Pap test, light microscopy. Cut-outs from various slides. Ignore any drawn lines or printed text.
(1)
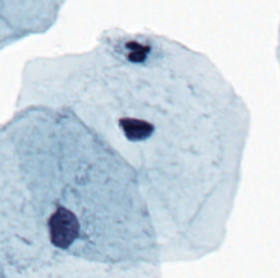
{"finding": "superficial squamous cell(s)", "category": "normal cellular component"}
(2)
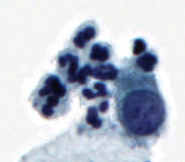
{"finding": "ASC-H", "category": "epithelial cell abnormality, squamous"}
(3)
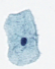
{"finding": "intermediate squamous cell(s)", "category": "normal cellular component"}
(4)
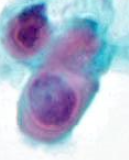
{"finding": "HSIL", "category": "epithelial cell abnormality, squamous"}
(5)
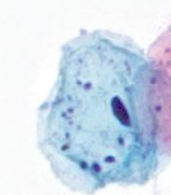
{"finding": "superficial squamous cell(s)", "category": "normal cellular component"}
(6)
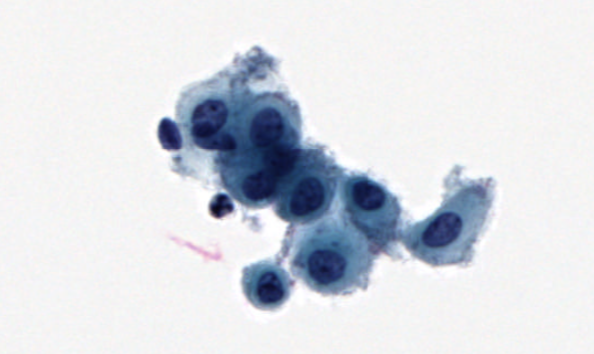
{"finding": "ASC-H", "category": "epithelial cell abnormality, squamous"}
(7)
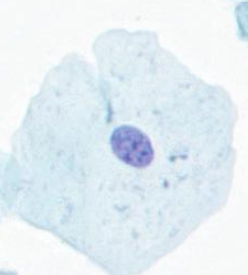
{"finding": "intermediate squamous cell(s)", "category": "normal cellular component"}
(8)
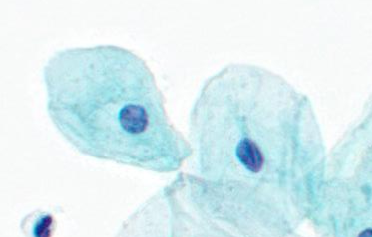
{"finding": "intermediate squamous cell(s)", "category": "normal cellular component"}